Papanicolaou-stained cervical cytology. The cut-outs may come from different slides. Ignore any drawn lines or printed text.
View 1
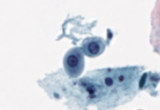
Finding: parabasal cell(s)
Category: normal cellular component
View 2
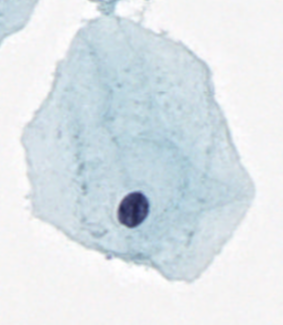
Finding: intermediate squamous cell(s)
Category: normal cellular component
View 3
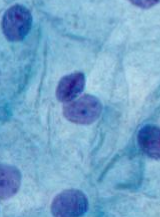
Finding: intermediate squamous cell(s)
Category: normal cellular component
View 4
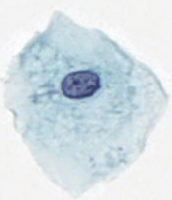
Finding: intermediate squamous cell(s)
Category: normal cellular component
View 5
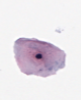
Finding: superficial squamous cell(s)
Category: normal cellular component